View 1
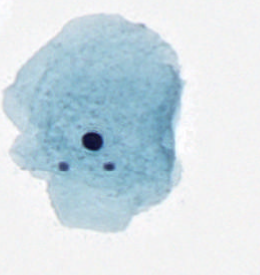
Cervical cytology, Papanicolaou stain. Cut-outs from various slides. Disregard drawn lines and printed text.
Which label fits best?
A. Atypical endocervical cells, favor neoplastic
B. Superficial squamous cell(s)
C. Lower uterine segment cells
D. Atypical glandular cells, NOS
B. Superficial squamous cell(s)
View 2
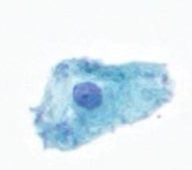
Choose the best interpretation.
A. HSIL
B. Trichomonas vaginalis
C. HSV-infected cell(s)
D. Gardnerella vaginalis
D. Gardnerella vaginalis
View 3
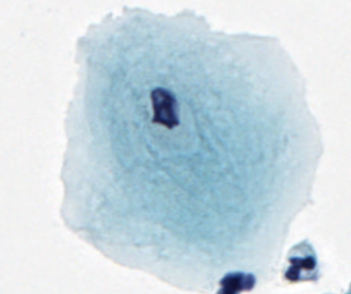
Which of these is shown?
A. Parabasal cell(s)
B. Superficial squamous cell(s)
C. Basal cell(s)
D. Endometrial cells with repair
B. Superficial squamous cell(s)